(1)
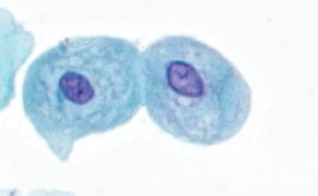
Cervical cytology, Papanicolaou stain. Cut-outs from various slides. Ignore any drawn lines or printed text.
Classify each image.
Read as squamous metaplasia.
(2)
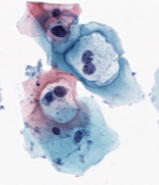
Interpretation: LSIL.
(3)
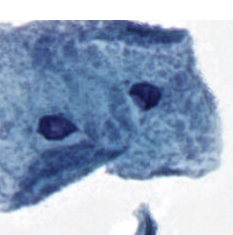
Gardnerella vaginalis. Category: organism.
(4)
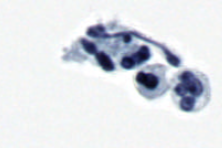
The finding here is polymorphonuclear neutrophil(s).
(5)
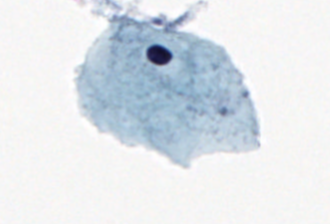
The finding here is intermediate squamous cell(s).
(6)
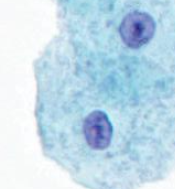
Gardnerella vaginalis. Category: organism.
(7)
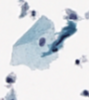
Seen here: superficial squamous cell(s) (category: normal cellular component).
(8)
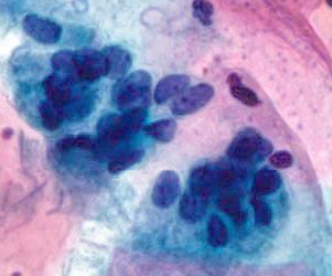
Read as endocervical glandular cell(s).